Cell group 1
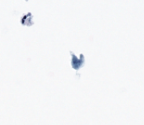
Gynecologic cytology (Pap test).
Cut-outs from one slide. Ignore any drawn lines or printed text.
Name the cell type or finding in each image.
Seen here: Trichomonas vaginalis (category: organism).
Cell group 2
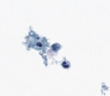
This shows Trichomonas vaginalis.
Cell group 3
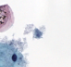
The finding here is Trichomonas vaginalis.
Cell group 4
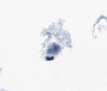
Trichomonas vaginalis.
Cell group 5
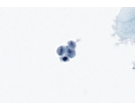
Trichomonas vaginalis.
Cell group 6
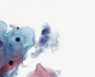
Read as Trichomonas vaginalis.